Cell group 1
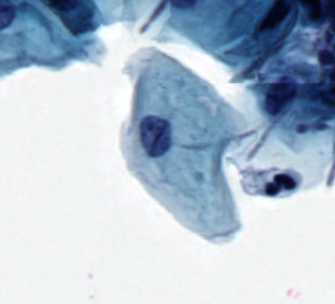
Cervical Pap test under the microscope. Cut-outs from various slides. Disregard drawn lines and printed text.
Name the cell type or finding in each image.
Interpretation: fungal organisms morphologically consistent with Candida spp.
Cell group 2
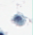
This shows Trichomonas vaginalis.
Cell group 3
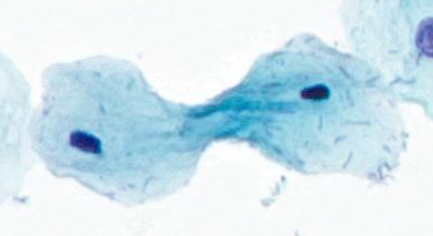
Superficial squamous cell(s).
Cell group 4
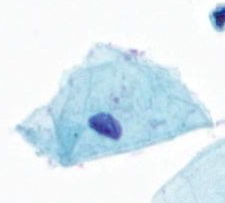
This shows intermediate squamous cell(s).